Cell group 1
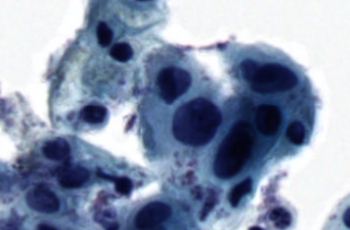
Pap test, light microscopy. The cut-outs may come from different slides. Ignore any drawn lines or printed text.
Finding: high-grade squamous intraepithelial lesion (HSIL)
Category: epithelial cell abnormality, squamous
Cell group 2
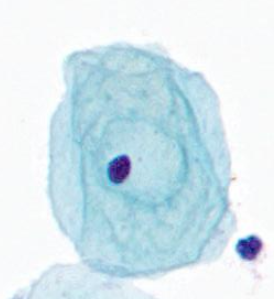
Finding: superficial squamous cell(s)
Category: normal cellular component